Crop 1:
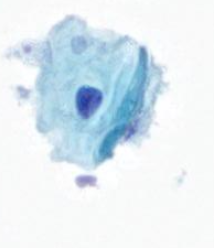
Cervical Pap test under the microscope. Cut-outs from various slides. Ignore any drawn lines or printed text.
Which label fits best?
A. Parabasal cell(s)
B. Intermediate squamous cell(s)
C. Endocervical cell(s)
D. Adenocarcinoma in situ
B. Intermediate squamous cell(s)
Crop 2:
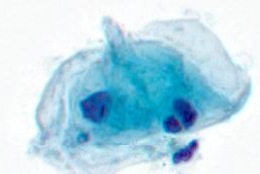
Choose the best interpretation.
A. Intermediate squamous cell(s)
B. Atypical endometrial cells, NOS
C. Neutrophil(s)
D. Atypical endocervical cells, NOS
A. Intermediate squamous cell(s)
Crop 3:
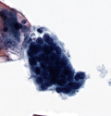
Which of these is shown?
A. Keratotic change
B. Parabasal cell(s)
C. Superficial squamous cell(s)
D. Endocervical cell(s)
D. Endocervical cell(s)